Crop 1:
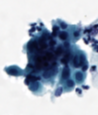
Cervical cytology, Papanicolaou stain.
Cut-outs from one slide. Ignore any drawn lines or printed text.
Interpretation: squamous metaplasia.
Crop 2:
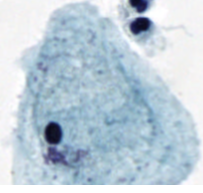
Superficial squamous cell(s).
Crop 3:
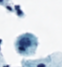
Read as squamous metaplasia.
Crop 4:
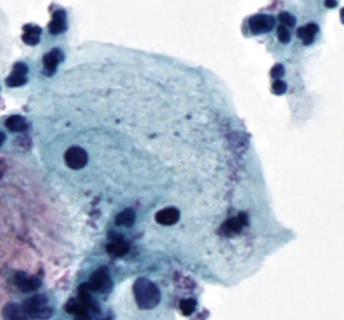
Interpretation: superficial squamous cell(s).
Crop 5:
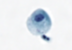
Parabasal cell(s).